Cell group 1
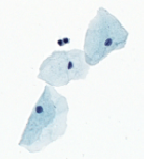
Cervical Pap test under the microscope.
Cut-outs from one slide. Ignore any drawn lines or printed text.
Intermediate squamous cell(s). Category: normal cellular component.
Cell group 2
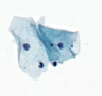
Superficial squamous cell(s). Category: normal cellular component.
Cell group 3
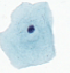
Superficial squamous cell(s). Category: normal cellular component.